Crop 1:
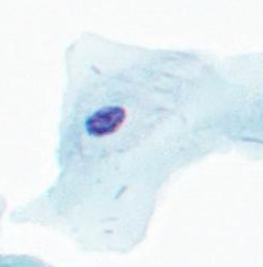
Gynecologic cytology (Pap test).
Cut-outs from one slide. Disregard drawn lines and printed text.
Superficial squamous cell(s). Category: normal cellular component.
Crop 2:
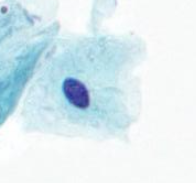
The finding here is superficial squamous cell(s).
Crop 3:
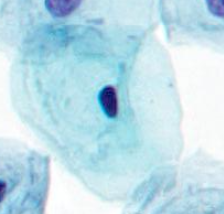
Superficial squamous cell(s). Category: normal cellular component.